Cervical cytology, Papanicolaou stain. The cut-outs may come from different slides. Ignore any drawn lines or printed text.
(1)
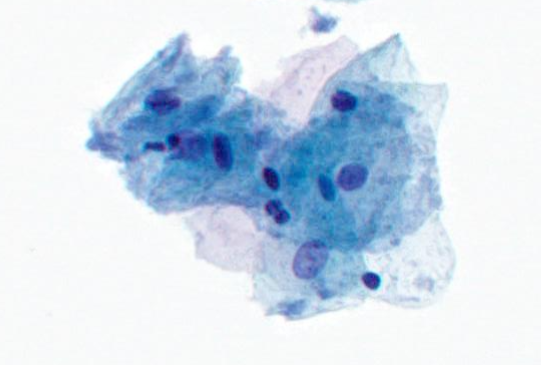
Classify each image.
Interpretation: Gardnerella vaginalis.
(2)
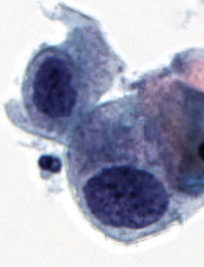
Read as HSIL.
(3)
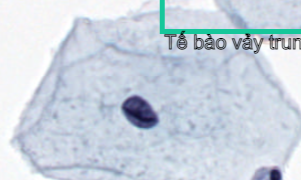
Intermediate squamous cell(s).
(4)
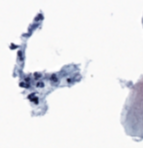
This shows neutrophil(s).
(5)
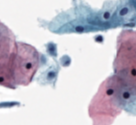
Trichomonas vaginalis.
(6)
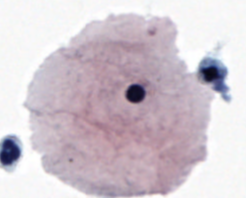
The finding here is superficial squamous cell(s).
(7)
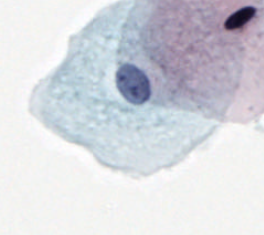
Intermediate squamous cell(s). Category: normal cellular component.
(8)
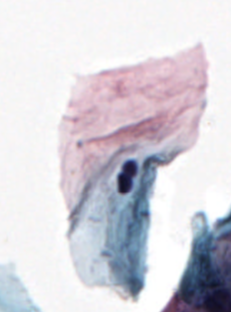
Seen here: superficial squamous cell(s) (category: normal cellular component).